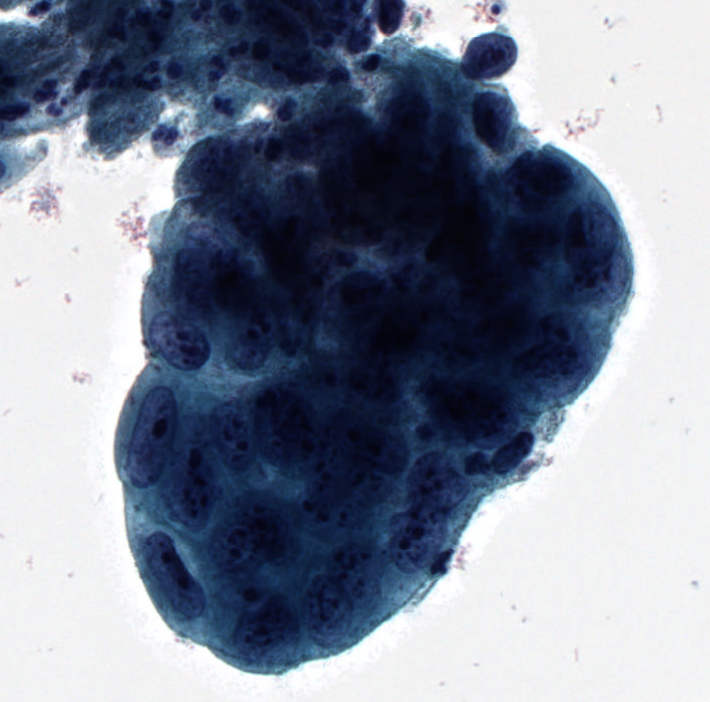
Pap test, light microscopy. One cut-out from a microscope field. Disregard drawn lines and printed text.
The finding here is high-grade squamous intraepithelial lesion (HSIL).